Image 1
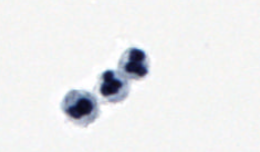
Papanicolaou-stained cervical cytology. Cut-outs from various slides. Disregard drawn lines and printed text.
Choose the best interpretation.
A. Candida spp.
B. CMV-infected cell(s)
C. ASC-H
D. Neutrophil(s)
D. Neutrophil(s)
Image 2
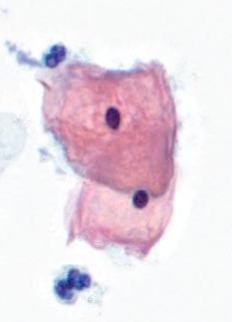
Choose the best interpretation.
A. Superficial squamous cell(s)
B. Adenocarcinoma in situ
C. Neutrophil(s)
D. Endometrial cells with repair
A. Superficial squamous cell(s)